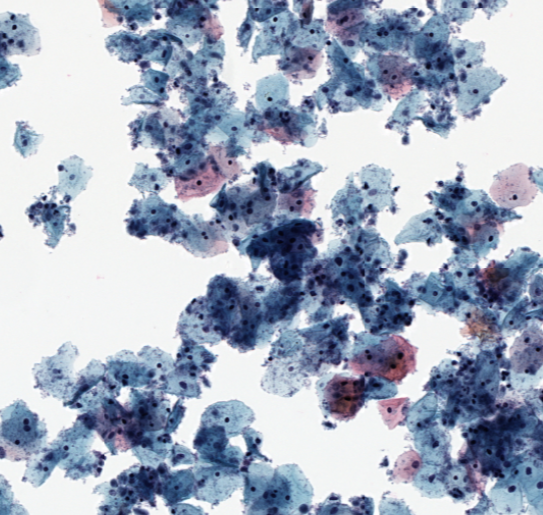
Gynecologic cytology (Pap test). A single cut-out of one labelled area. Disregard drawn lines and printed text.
Finding: Gardnerella vaginalis
Category: organism